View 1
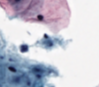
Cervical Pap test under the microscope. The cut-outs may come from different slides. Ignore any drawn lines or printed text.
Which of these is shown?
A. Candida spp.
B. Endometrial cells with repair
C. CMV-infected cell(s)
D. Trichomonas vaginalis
D. Trichomonas vaginalis
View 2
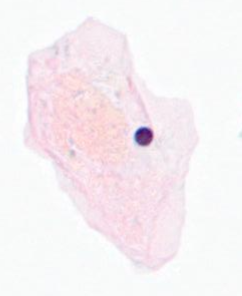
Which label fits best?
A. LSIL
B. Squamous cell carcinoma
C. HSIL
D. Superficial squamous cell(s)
D. Superficial squamous cell(s)
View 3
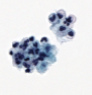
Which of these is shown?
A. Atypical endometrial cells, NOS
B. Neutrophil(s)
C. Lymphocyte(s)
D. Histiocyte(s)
B. Neutrophil(s)